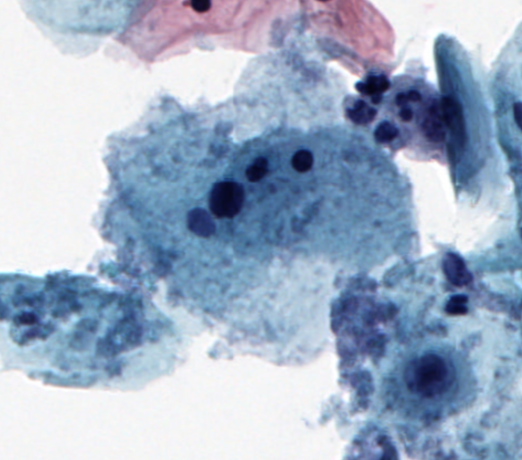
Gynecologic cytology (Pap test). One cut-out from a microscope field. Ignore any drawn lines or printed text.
Read as shift in flora suggestive of bacterial vaginosis.